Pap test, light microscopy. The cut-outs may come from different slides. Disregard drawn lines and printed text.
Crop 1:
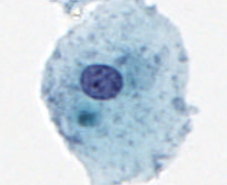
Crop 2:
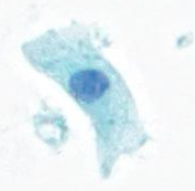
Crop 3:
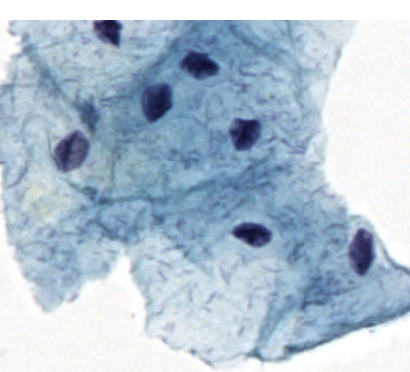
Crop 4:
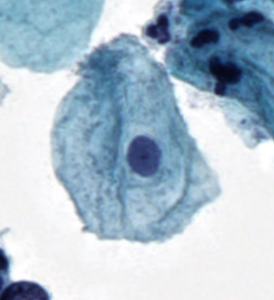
Crop 1: intermediate squamous cell(s)
Crop 2: squamous metaplasia
Crop 3: superficial squamous cell(s)
Crop 4: intermediate squamous cell(s)